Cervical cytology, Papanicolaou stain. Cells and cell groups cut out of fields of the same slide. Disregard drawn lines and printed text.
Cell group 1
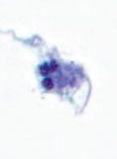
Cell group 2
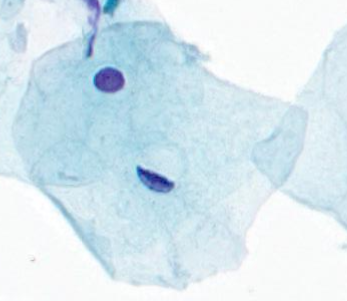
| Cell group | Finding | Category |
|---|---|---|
| 1 | neutrophil(s) | - |
| 2 | superficial squamous cell(s) | normal cellular component |